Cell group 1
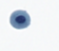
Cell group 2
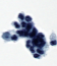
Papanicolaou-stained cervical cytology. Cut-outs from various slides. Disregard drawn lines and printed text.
Cell group 1: parabasal cell(s)
Cell group 2: neutrophil(s)